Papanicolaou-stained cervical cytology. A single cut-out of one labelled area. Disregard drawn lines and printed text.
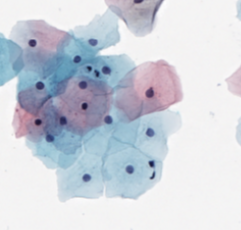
This shows intermediate squamous cell(s).